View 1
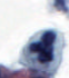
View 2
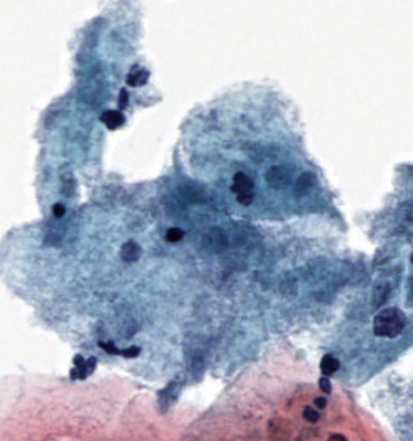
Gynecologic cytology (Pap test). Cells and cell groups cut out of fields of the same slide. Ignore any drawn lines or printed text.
View 1: neutrophil(s)
View 2: Gardnerella vaginalis